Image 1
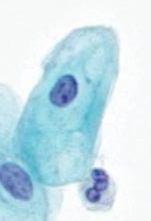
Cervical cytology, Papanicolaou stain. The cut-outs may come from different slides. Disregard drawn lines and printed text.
{"finding": "squamous metaplasia", "category": "non-neoplastic finding"}
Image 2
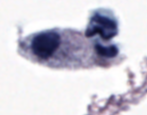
{"finding": "histiocyte(s)"}
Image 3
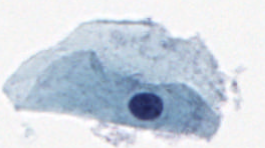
{"finding": "intermediate squamous cell(s)", "category": "normal cellular component"}
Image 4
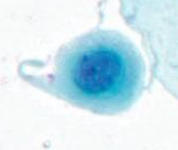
{"finding": "squamous metaplasia", "category": "non-neoplastic finding"}
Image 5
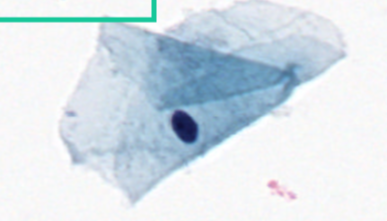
{"finding": "superficial squamous cell(s)", "category": "normal cellular component"}
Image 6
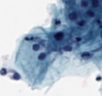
{"finding": "ASC-US", "category": "epithelial cell abnormality, squamous"}
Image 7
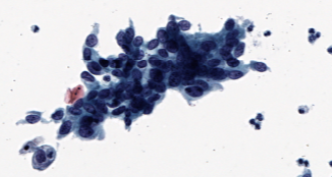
{"finding": "HSIL", "category": "epithelial cell abnormality, squamous"}
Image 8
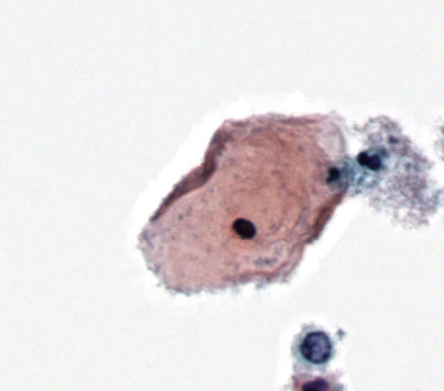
{"finding": "superficial squamous cell(s)", "category": "normal cellular component"}